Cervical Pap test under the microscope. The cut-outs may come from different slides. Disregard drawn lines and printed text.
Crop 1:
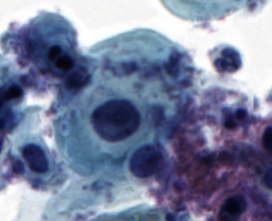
Interpretation: ASC-H.
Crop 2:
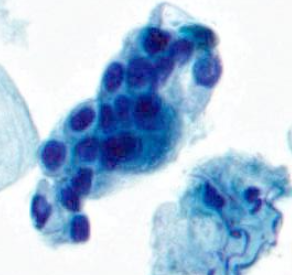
The finding here is endocervical glandular cell(s).
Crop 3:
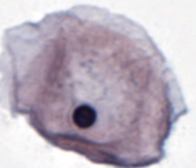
Superficial squamous cell(s). Category: normal cellular component.
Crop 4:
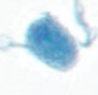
This shows Trichomonas vaginalis.
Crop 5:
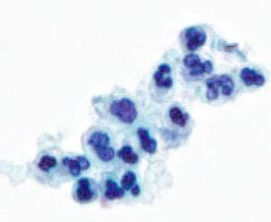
Read as polymorphonuclear neutrophil(s).